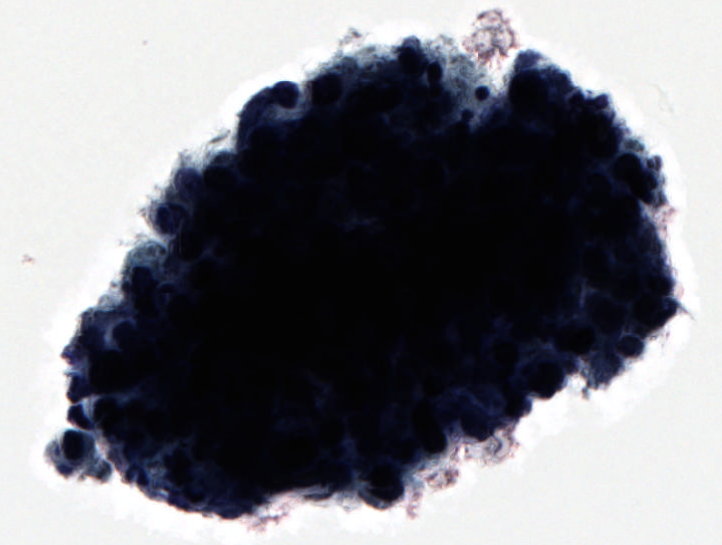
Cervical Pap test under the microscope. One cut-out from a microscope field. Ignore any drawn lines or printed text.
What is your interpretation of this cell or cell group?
Seen here: high-grade squamous intraepithelial lesion (HSIL) (category: epithelial cell abnormality, squamous).